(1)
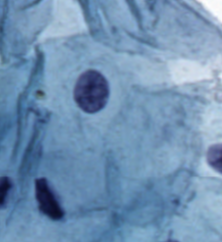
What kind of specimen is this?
Cervical cytology, Papanicolaou stain.
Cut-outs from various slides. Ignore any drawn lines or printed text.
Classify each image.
Intermediate squamous cell(s).
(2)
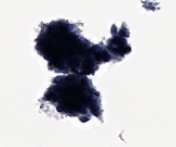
The finding here is high-grade squamous intraepithelial lesion (HSIL).
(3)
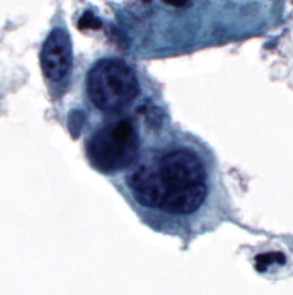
High-grade squamous intraepithelial lesion (HSIL). Category: epithelial cell abnormality, squamous.
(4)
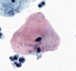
Read as superficial squamous cell(s).